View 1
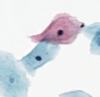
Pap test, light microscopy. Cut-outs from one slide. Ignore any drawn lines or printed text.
This shows superficial squamous cell(s).
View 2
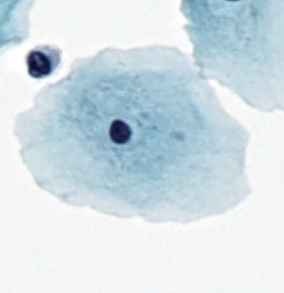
Read as superficial squamous cell(s).